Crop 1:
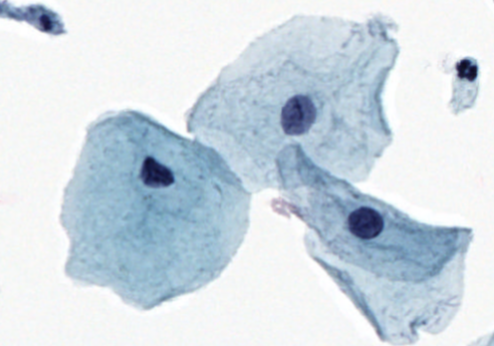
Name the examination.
Papanicolaou-stained cervical cytology.
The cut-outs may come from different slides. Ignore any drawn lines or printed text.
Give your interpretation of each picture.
The finding here is intermediate squamous cell(s).
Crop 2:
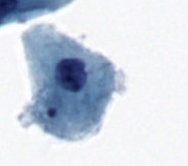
Interpretation: intermediate squamous cell(s).
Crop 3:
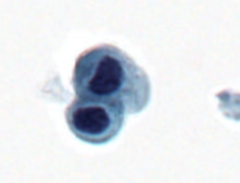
Interpretation: ASC-H.
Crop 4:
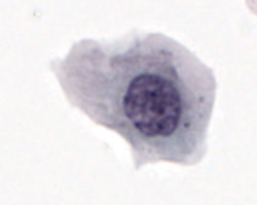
This shows ASC-US.